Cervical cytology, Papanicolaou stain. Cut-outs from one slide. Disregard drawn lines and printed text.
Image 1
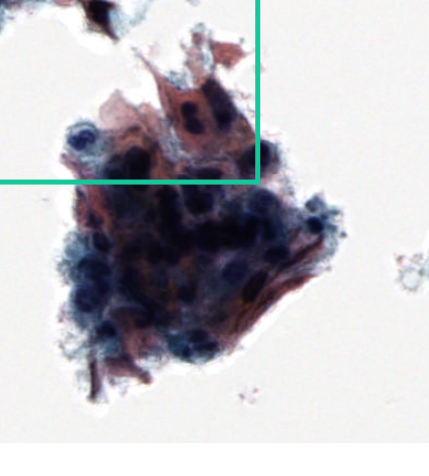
Squamous cell carcinoma. Category: epithelial cell abnormality, squamous.
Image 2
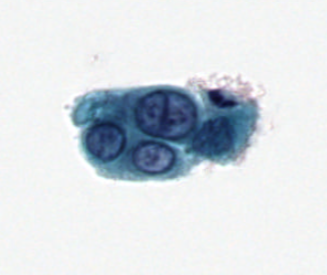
This shows HSIL.